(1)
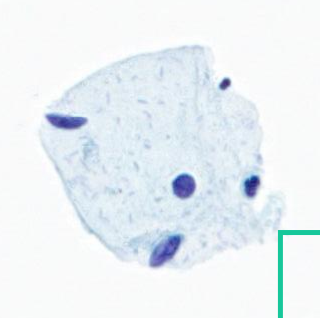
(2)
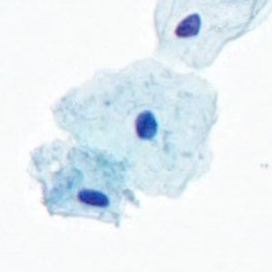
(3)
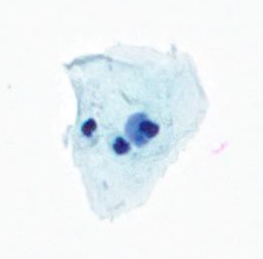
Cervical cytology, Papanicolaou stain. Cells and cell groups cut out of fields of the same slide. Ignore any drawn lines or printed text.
Image 1: superficial squamous cell(s)
Image 2: superficial squamous cell(s)
Image 3: intermediate squamous cell(s)